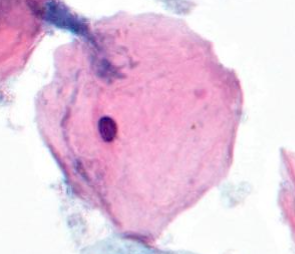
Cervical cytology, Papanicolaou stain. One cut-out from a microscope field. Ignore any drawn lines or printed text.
Finding: superficial squamous cell(s)
Category: normal cellular component